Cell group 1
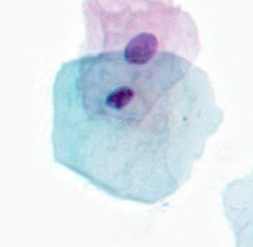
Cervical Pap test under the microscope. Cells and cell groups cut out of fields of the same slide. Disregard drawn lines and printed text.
Finding: superficial squamous cell(s)
Category: normal cellular component
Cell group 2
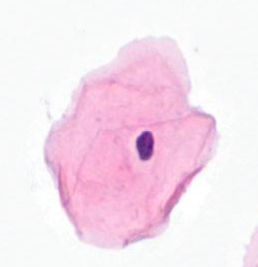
Finding: superficial squamous cell(s)
Category: normal cellular component
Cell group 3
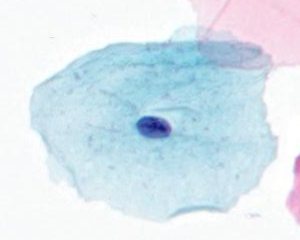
Finding: intermediate squamous cell(s)
Category: normal cellular component
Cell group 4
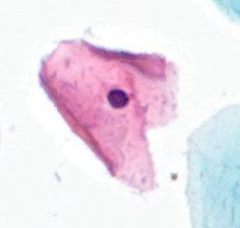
Finding: superficial squamous cell(s)
Category: normal cellular component